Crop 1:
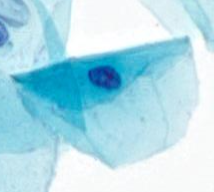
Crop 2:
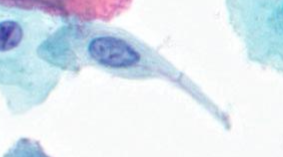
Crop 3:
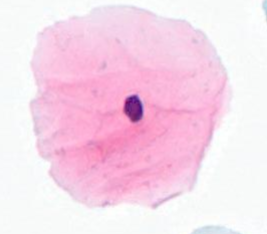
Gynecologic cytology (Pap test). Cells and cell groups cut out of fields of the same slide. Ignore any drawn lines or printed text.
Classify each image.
Crop 1: intermediate squamous cell(s)
Crop 2: squamous metaplasia
Crop 3: superficial squamous cell(s)